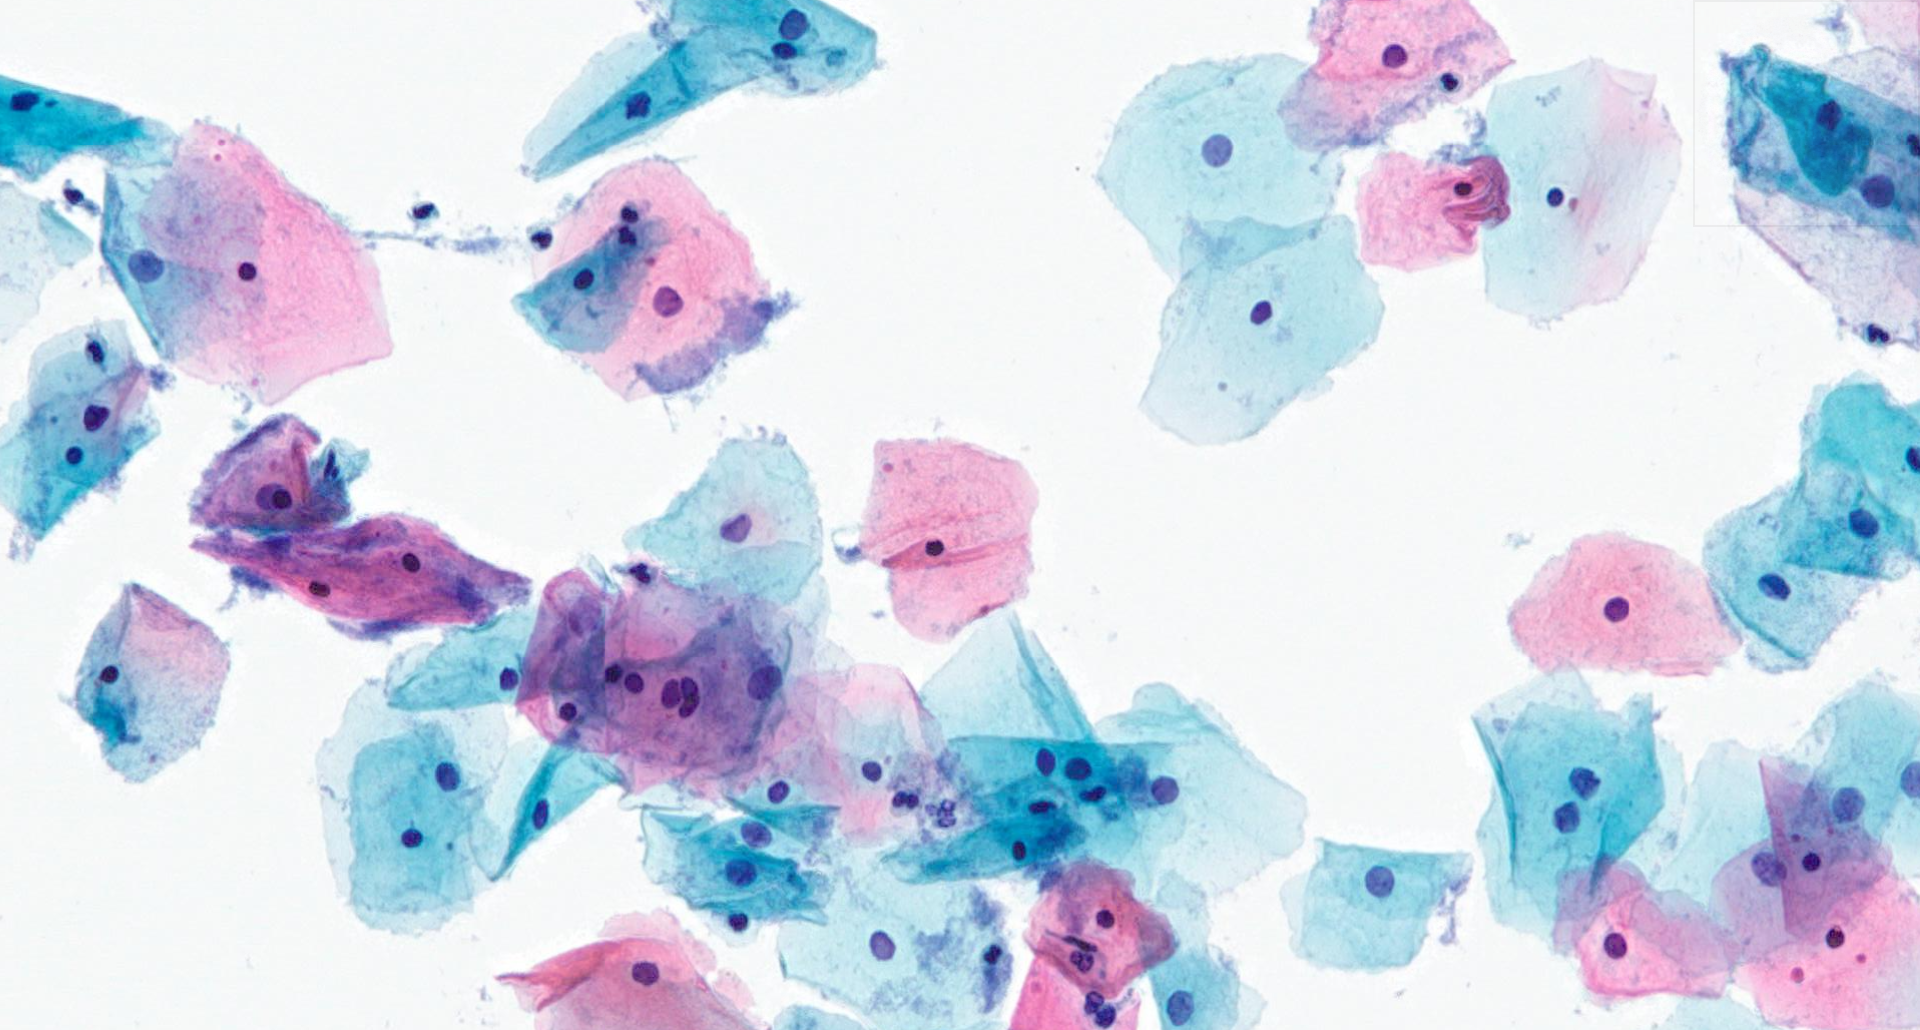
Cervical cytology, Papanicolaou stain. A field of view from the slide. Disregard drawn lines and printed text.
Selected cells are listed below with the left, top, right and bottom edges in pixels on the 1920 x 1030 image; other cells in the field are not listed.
Superficial squamous cell(s) at left=20, top=561, right=255, bottom=809
Superficial squamous cell(s) at left=183, top=487, right=535, bottom=656
Superficial squamous cell(s) at left=447, top=0, right=920, bottom=410
Intermediate squamous cell(s) at left=1049, top=0, right=1387, bottom=286
Intermediate squamous cell(s) at left=1277, top=805, right=1489, bottom=1003